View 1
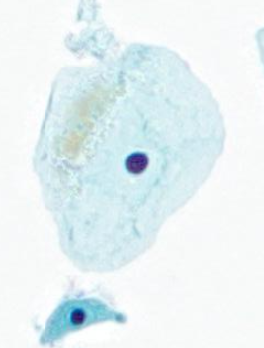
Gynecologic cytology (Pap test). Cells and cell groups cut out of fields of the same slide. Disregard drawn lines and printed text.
Finding: superficial squamous cell(s)
Category: normal cellular component
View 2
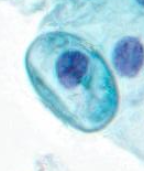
Finding: atypical squamous cells, cannot exclude HSIL (ASC-H)
Category: epithelial cell abnormality, squamous